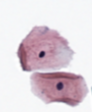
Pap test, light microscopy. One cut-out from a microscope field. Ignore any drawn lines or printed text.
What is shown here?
Superficial squamous cell(s). Category: normal cellular component.